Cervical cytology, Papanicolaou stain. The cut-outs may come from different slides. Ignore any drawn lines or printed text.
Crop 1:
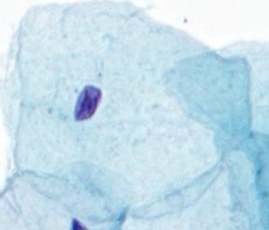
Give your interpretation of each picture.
This shows intermediate squamous cell(s).
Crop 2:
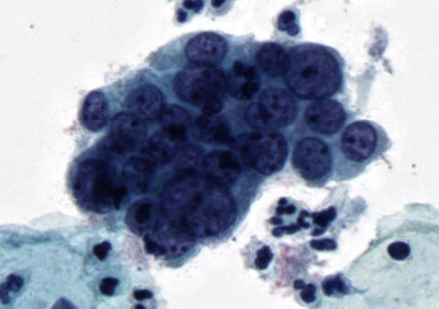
Adenocarcinoma, not otherwise specified.
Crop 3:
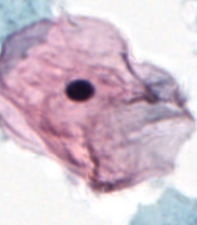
This shows superficial squamous cell(s).
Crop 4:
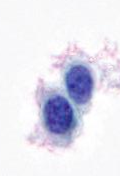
High-grade squamous intraepithelial lesion (HSIL).
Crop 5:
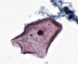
This shows superficial squamous cell(s).